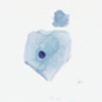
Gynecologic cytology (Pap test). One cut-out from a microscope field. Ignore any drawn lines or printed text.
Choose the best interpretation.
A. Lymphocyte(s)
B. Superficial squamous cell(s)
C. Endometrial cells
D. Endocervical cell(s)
B. Superficial squamous cell(s)